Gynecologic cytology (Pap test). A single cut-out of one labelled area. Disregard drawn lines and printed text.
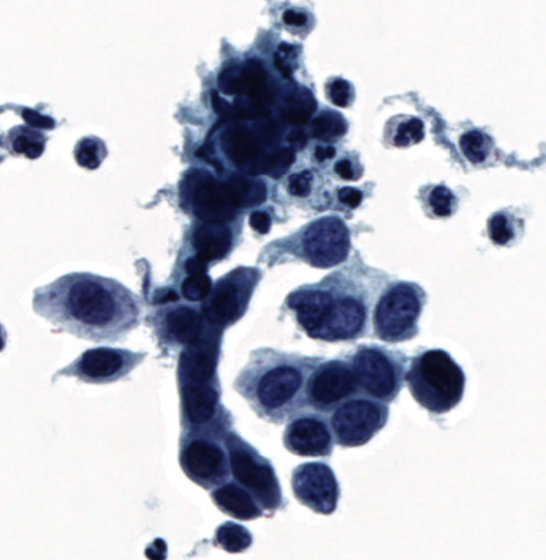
High-grade squamous intraepithelial lesion (HSIL).